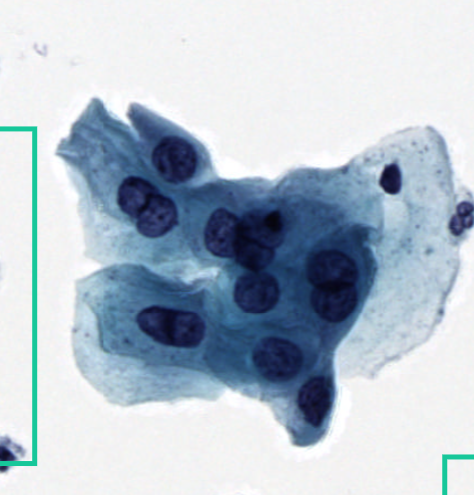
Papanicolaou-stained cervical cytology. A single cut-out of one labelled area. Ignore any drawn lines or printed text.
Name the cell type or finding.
ASC-H.